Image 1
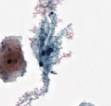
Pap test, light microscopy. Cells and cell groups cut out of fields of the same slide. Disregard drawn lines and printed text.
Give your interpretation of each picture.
Interpretation: fungal organisms morphologically consistent with Candida spp.
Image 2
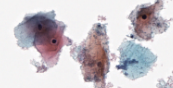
Squamous cell(s) with repair.